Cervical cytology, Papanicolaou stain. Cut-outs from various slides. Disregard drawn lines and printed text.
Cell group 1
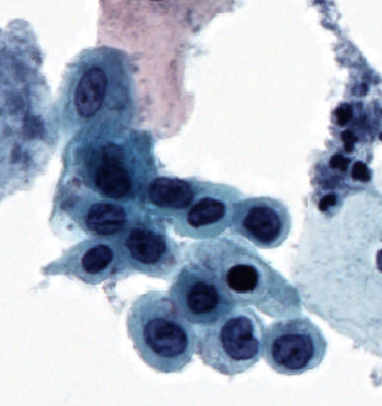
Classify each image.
This shows HSIL.
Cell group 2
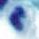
Read as polymorphonuclear neutrophil(s).
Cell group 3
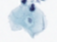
Read as squamous cell(s) with a perinuclear halo.
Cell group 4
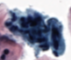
Interpretation: endocervical cell(s).
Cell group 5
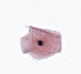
This shows superficial squamous cell(s).
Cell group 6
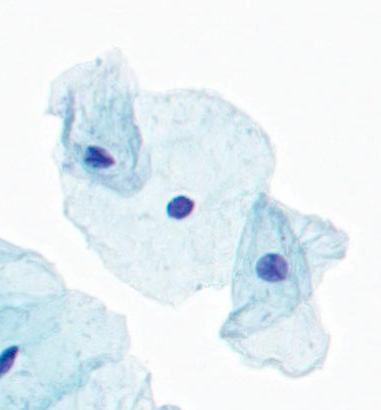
Interpretation: intermediate squamous cell(s).
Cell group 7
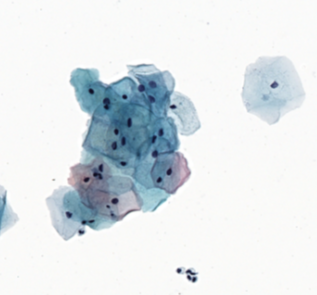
The finding here is superficial squamous cell(s).
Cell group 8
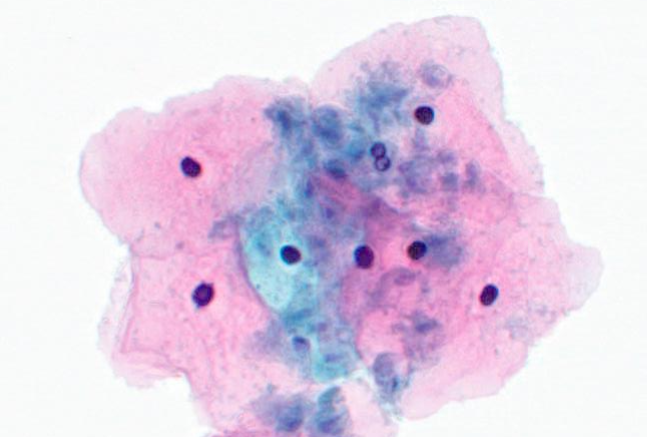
Interpretation: Trichomonas vaginalis.